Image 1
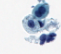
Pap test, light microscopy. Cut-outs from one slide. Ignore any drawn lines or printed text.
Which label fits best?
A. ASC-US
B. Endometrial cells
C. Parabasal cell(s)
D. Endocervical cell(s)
C. Parabasal cell(s)
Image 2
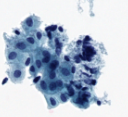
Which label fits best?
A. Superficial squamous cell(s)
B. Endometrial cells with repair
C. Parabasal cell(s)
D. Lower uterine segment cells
C. Parabasal cell(s)
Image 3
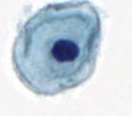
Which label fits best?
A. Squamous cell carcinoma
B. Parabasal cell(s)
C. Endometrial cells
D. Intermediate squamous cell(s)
B. Parabasal cell(s)